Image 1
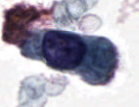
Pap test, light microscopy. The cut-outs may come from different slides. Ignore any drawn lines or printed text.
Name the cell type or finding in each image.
Endocervical glandular cell(s). Category: normal cellular component.
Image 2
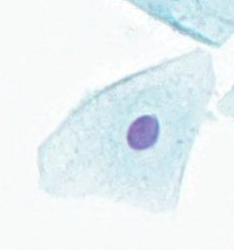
The finding here is intermediate squamous cell(s).
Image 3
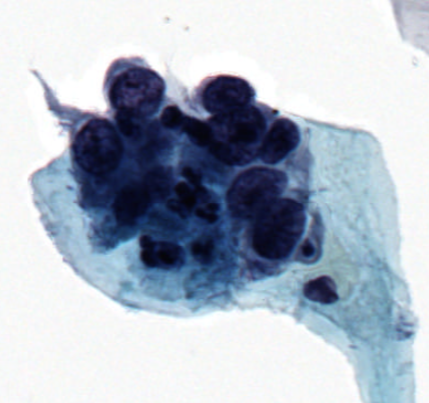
This shows adenocarcinoma, NOS.
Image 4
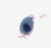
Read as basal cell(s).
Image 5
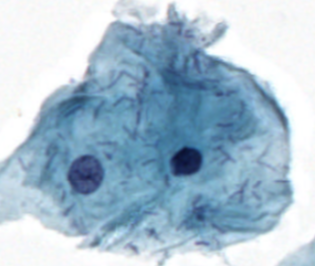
The finding here is intermediate squamous cell(s).
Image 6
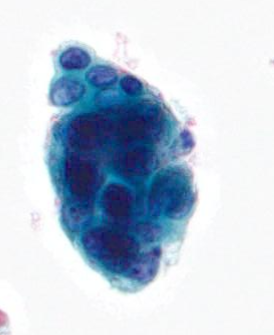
High-grade squamous intraepithelial lesion (HSIL).
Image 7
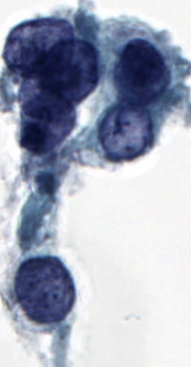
Interpretation: endometrial cells.
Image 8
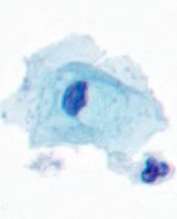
Interpretation: intermediate squamous cell(s).